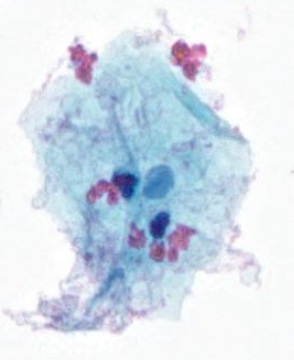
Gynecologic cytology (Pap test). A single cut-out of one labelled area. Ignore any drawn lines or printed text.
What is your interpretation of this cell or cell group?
Interpretation: intermediate squamous cell(s).